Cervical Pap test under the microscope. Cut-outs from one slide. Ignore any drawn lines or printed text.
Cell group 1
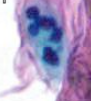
Finding: neutrophil(s)
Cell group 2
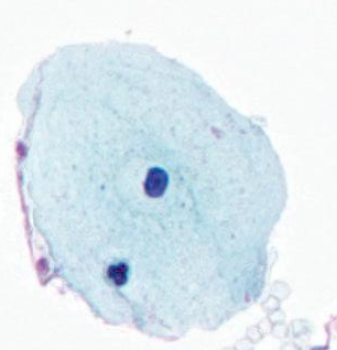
Finding: superficial squamous cell(s)
Category: normal cellular component
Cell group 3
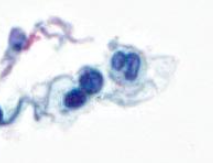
Finding: neutrophil(s)
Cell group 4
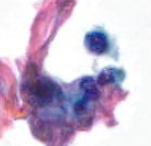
Finding: neutrophil(s)
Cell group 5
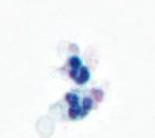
Finding: neutrophil(s)
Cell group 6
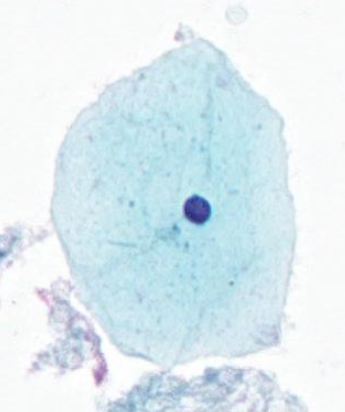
Finding: superficial squamous cell(s)
Category: normal cellular component
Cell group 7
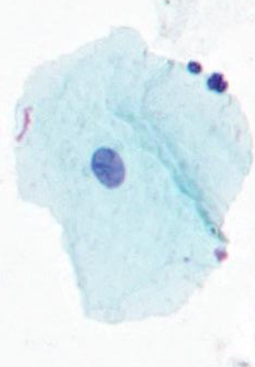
Finding: intermediate squamous cell(s)
Category: normal cellular component
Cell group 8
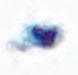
Finding: neutrophil(s)